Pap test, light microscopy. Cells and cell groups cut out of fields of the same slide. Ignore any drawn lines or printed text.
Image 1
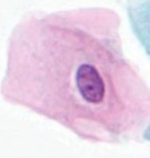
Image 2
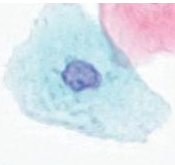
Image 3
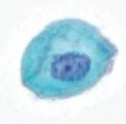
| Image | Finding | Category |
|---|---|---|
| 1 | keratotic change | non-neoplastic finding |
| 2 | intermediate squamous cell(s) | normal cellular component |
| 3 | parabasal cell(s) | normal cellular component |